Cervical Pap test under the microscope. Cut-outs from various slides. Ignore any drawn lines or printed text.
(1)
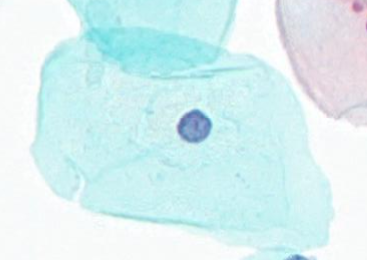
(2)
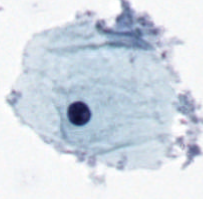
Image 1: intermediate squamous cell(s)
Image 2: intermediate squamous cell(s)